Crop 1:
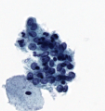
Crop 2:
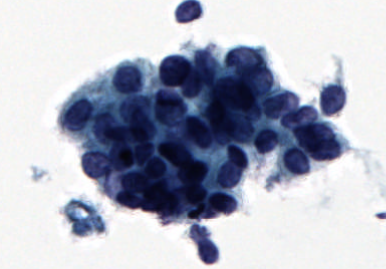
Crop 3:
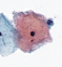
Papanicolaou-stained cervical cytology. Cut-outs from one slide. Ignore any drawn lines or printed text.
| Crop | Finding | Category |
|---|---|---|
| 1 | HSIL | epithelial cell abnormality, squamous |
| 2 | HSIL | epithelial cell abnormality, squamous |
| 3 | superficial squamous cell(s) | normal cellular component |